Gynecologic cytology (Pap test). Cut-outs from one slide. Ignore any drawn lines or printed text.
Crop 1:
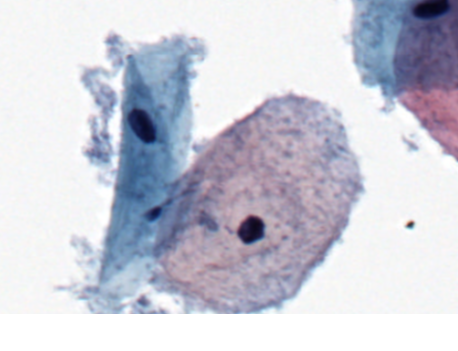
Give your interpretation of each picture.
Gardnerella vaginalis (shift in flora suggestive of bacterial vaginosis).
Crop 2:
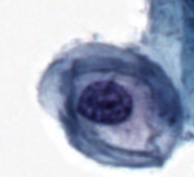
Interpretation: LSIL.
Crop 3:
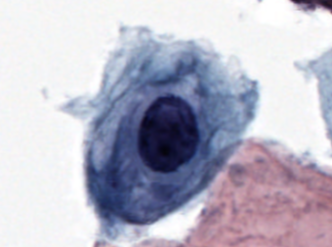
LSIL. Category: epithelial cell abnormality, squamous.
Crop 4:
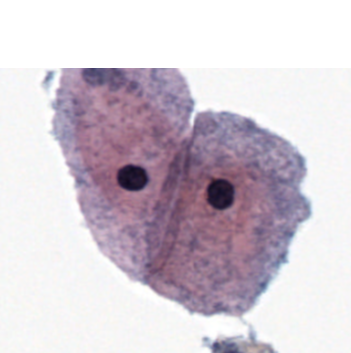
This shows superficial squamous cell(s).
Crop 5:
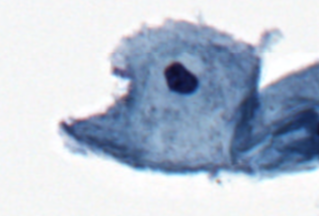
This shows Gardnerella vaginalis (shift in flora suggestive of bacterial vaginosis).